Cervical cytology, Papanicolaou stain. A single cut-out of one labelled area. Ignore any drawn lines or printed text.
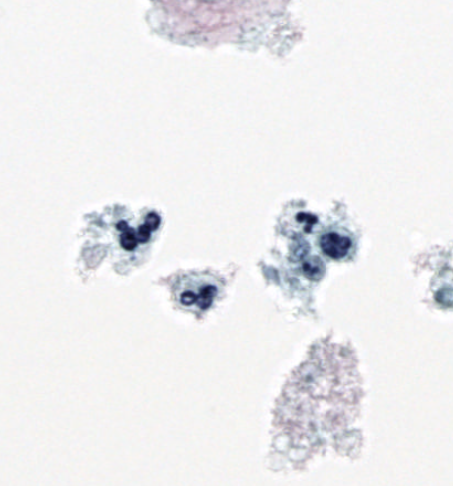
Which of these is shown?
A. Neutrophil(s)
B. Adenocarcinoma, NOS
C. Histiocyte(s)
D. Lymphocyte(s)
A. Neutrophil(s)